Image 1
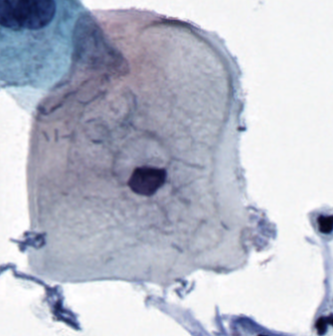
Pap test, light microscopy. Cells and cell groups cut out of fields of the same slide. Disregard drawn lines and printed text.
Finding: superficial squamous cell(s)
Category: normal cellular component
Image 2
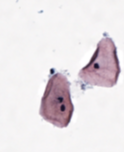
Finding: superficial squamous cell(s)
Category: normal cellular component
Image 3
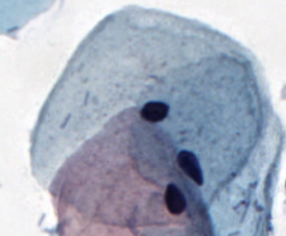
Finding: intermediate squamous cell(s)
Category: normal cellular component
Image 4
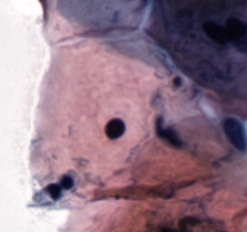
Finding: superficial squamous cell(s)
Category: normal cellular component
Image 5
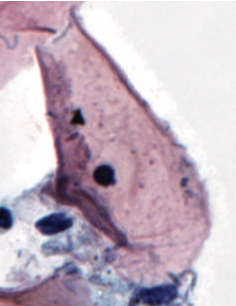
Finding: superficial squamous cell(s)
Category: normal cellular component
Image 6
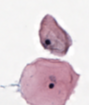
Finding: superficial squamous cell(s)
Category: normal cellular component